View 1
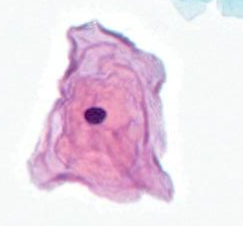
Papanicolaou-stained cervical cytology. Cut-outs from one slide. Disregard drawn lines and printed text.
Seen here: superficial squamous cell(s) (category: normal cellular component).
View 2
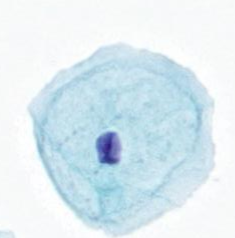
Intermediate squamous cell(s).